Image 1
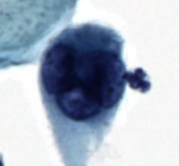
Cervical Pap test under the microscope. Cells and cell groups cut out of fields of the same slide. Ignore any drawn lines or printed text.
Atypical glandular cells, favor neoplastic (AGC-FN).
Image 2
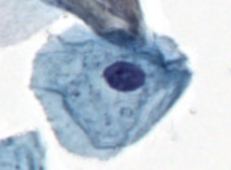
The finding here is intermediate squamous cell(s).
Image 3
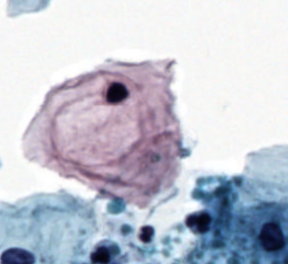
Read as superficial squamous cell(s).
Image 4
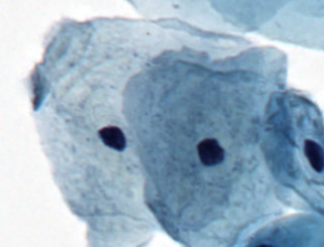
Seen here: intermediate squamous cell(s) (category: normal cellular component).
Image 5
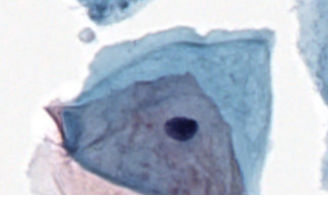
The finding here is intermediate squamous cell(s).
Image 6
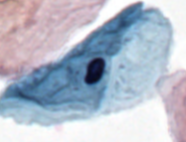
Read as intermediate squamous cell(s).
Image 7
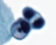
Interpretation: atypical glandular cells, favor neoplastic (AGC-FN).
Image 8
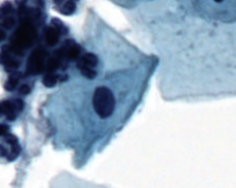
Intermediate squamous cell(s). Category: normal cellular component.